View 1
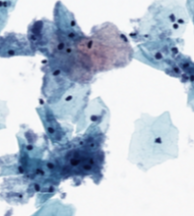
Gynecologic cytology (Pap test).
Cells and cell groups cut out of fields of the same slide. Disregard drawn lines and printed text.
Gardnerella vaginalis. Category: organism.
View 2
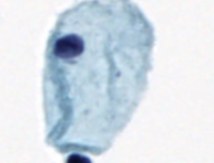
Superficial squamous cell(s).